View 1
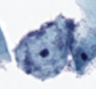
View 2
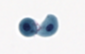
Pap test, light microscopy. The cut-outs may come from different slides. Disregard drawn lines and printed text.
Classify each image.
View 1: Gardnerella vaginalis (shift in flora suggestive of bacterial vaginosis)
View 2: parabasal cell(s)